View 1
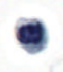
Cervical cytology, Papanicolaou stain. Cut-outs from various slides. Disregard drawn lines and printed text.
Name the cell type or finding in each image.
Read as parabasal cell(s).
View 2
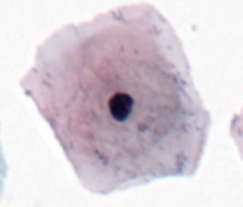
Superficial squamous cell(s). Category: normal cellular component.
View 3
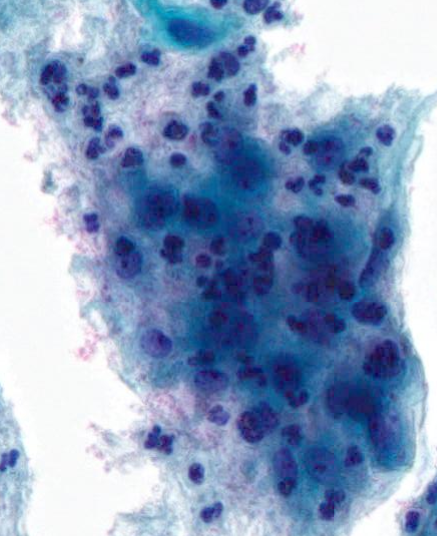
The finding here is atypical squamous cells, cannot exclude HSIL (ASC-H).
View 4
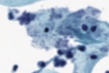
Gardnerella vaginalis.